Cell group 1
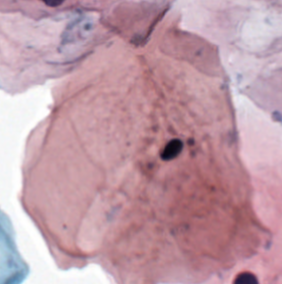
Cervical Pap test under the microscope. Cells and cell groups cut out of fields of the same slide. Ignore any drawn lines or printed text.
Superficial squamous cell(s).
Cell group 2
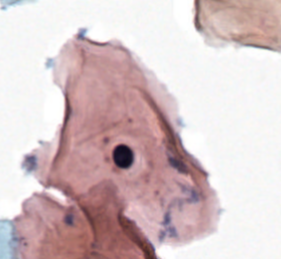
This shows superficial squamous cell(s).
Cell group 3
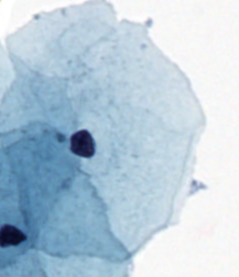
Interpretation: intermediate squamous cell(s).
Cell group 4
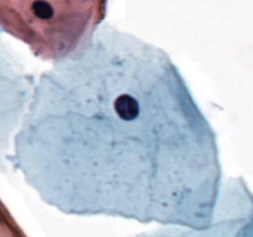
Interpretation: intermediate squamous cell(s).